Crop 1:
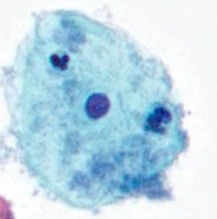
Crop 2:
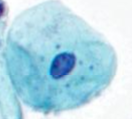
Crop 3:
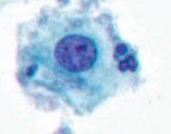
Cervical Pap test under the microscope.
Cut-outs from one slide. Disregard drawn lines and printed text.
Crop 1: shift in flora suggestive of bacterial vaginosis
Crop 2: ASC-US
Crop 3: ASC-US